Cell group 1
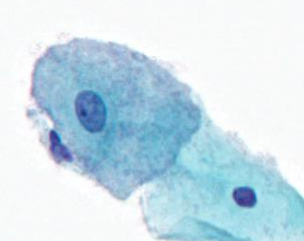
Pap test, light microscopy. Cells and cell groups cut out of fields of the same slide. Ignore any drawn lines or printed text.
Seen here: Gardnerella vaginalis (shift in flora suggestive of bacterial vaginosis) (category: organism).
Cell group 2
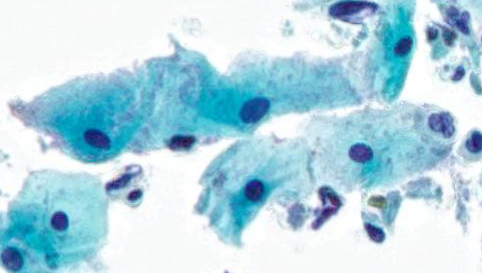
Intermediate squamous cell(s).